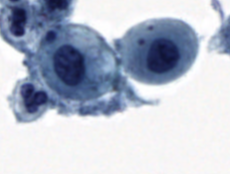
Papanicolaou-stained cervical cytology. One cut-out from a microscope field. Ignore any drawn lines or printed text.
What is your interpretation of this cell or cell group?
Squamous metaplasia. Category: non-neoplastic finding.